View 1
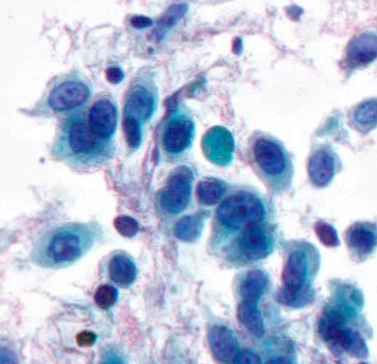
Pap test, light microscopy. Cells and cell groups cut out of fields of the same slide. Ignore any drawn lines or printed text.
Interpretation: HSIL.
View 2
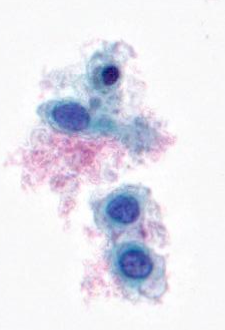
Read as HSIL.
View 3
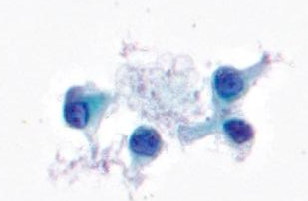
Read as HSIL.